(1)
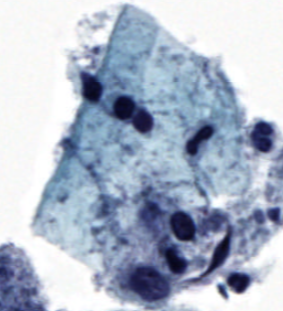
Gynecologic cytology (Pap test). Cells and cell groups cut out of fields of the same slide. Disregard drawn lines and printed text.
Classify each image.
This shows superficial squamous cell(s).
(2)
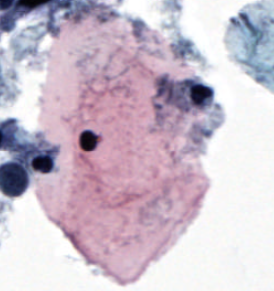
Seen here: superficial squamous cell(s) (category: normal cellular component).
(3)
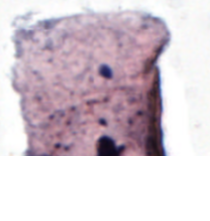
Read as superficial squamous cell(s).
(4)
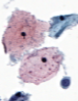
Read as superficial squamous cell(s).
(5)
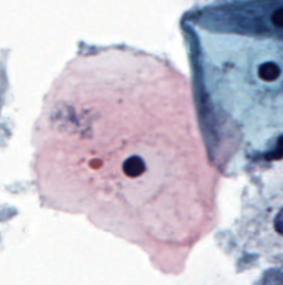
Superficial squamous cell(s). Category: normal cellular component.
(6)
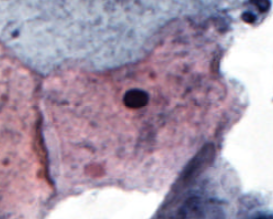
Seen here: superficial squamous cell(s) (category: normal cellular component).